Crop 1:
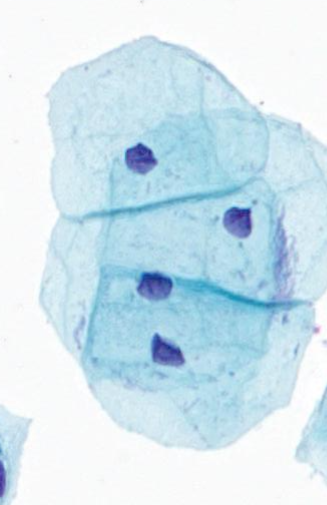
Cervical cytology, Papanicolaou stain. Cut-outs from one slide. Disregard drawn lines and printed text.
Finding: intermediate squamous cell(s)
Category: normal cellular component
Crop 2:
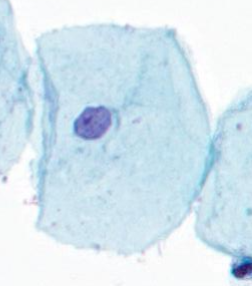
Finding: intermediate squamous cell(s)
Category: normal cellular component
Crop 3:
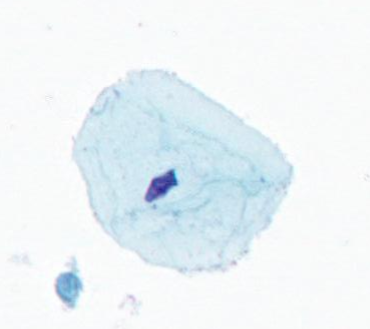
Finding: intermediate squamous cell(s)
Category: normal cellular component
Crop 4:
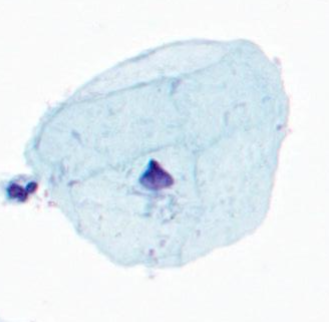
Finding: intermediate squamous cell(s)
Category: normal cellular component